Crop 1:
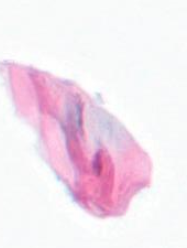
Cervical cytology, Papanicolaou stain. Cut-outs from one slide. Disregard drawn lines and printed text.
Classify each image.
Read as keratotic change.
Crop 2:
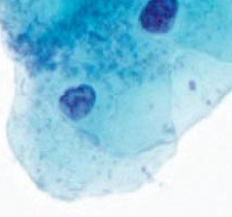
Shift in flora suggestive of bacterial vaginosis.
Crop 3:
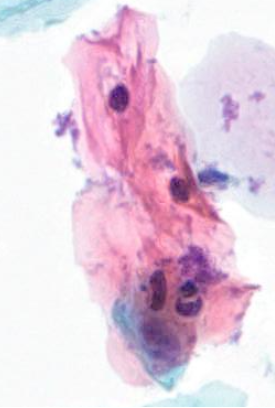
Superficial squamous cell(s). Category: normal cellular component.
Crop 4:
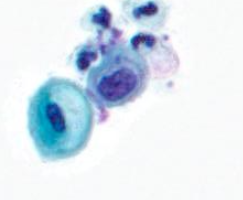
High-grade squamous intraepithelial lesion (HSIL). Category: epithelial cell abnormality, squamous.
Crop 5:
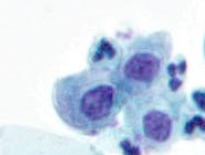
Seen here: high-grade squamous intraepithelial lesion (HSIL) (category: epithelial cell abnormality, squamous).
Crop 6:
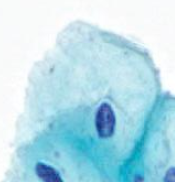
Read as superficial squamous cell(s).
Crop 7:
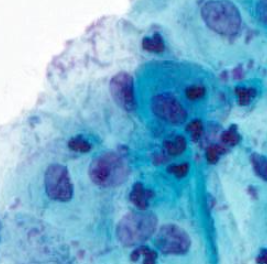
This shows shift in flora suggestive of bacterial vaginosis.
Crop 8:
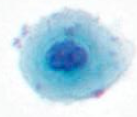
Squamous metaplasia.